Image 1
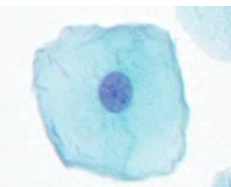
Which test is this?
Papanicolaou-stained cervical cytology.
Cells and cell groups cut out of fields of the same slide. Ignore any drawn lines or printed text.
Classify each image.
Seen here: intermediate squamous cell(s) (category: normal cellular component).
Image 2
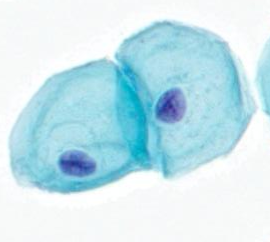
Read as intermediate squamous cell(s).
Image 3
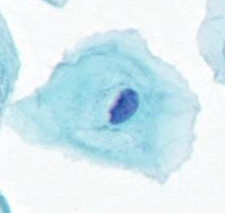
Interpretation: intermediate squamous cell(s).
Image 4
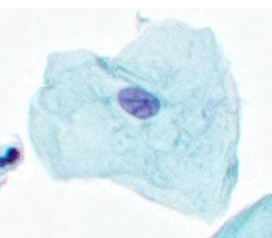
Intermediate squamous cell(s).
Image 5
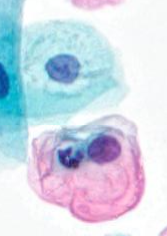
Seen here: ASC-US (category: epithelial cell abnormality, squamous).
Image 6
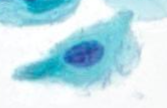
Read as squamous metaplasia.